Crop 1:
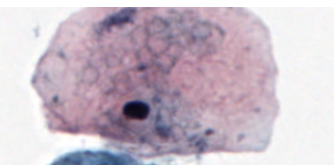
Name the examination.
Papanicolaou-stained cervical cytology.
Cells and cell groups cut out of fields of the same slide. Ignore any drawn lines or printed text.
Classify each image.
Read as superficial squamous cell(s).
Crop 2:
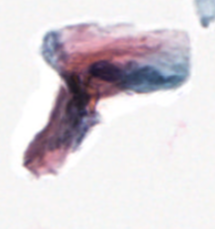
Interpretation: superficial squamous cell(s).
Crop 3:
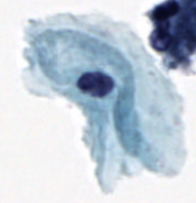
Intermediate squamous cell(s). Category: normal cellular component.
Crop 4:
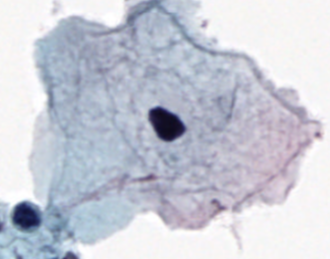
Superficial squamous cell(s). Category: normal cellular component.